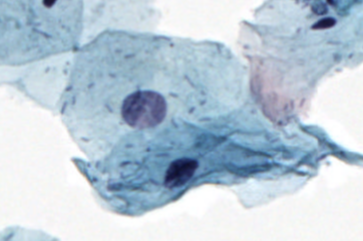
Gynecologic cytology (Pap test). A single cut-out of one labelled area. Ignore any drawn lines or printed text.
Finding: intermediate squamous cell(s)
Category: normal cellular component